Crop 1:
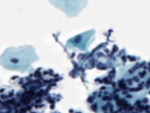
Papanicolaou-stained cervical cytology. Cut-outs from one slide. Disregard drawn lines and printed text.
Interpretation: fungal organisms morphologically consistent with Candida spp.
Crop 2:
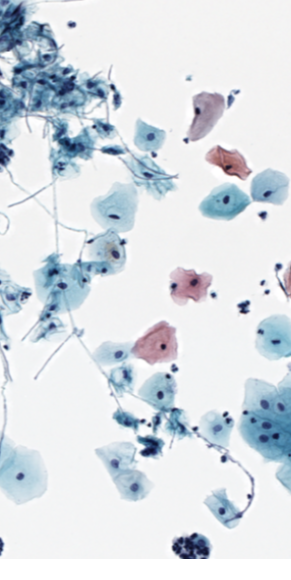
Interpretation: fungal organisms morphologically consistent with Candida spp.
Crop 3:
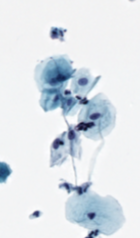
This shows fungal organisms morphologically consistent with Candida spp.
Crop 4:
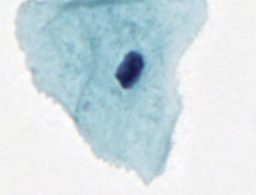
This shows superficial squamous cell(s).
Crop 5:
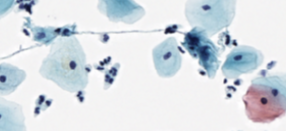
Read as fungal organisms morphologically consistent with Candida spp.